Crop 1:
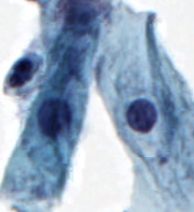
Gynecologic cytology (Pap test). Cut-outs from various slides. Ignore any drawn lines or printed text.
{"finding": "intermediate squamous cell(s)", "category": "normal cellular component"}
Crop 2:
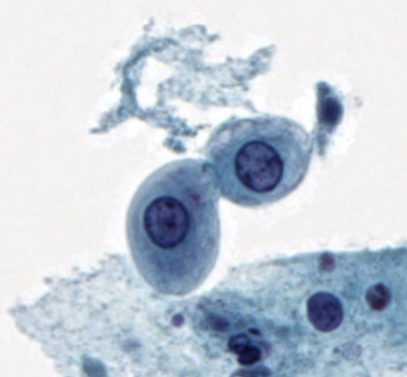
{"finding": "parabasal cell(s)", "category": "normal cellular component"}
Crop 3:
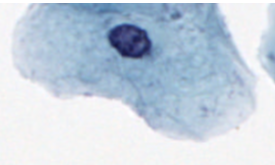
{"finding": "intermediate squamous cell(s)", "category": "normal cellular component"}
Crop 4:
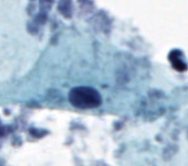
{"finding": "superficial squamous cell(s)", "category": "normal cellular component"}
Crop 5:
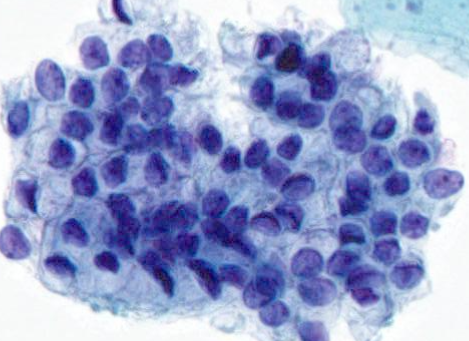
{"finding": "endocervical cell(s)", "category": "normal cellular component"}
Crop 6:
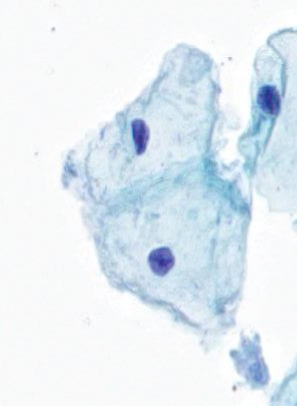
{"finding": "intermediate squamous cell(s)", "category": "normal cellular component"}
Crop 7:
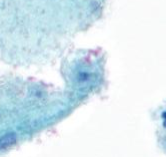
{"finding": "Trichomonas vaginalis", "category": "organism"}
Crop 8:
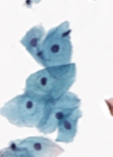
{"finding": "intermediate squamous cell(s)", "category": "normal cellular component"}